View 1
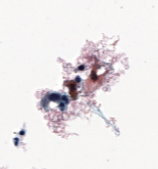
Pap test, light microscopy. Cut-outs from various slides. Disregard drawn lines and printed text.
Finding: HSIL
Category: epithelial cell abnormality, squamous
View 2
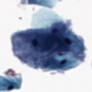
Finding: Gardnerella vaginalis (shift in flora suggestive of bacterial vaginosis)
Category: organism